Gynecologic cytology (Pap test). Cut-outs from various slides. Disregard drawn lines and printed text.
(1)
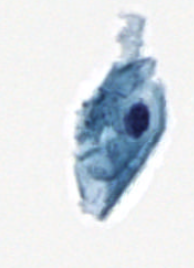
Interpretation: intermediate squamous cell(s).
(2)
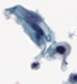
Seen here: intermediate squamous cell(s) (category: normal cellular component).